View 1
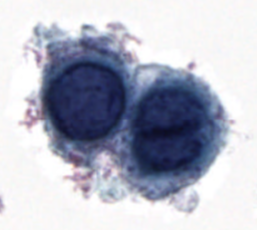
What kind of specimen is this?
Cervical cytology, Papanicolaou stain.
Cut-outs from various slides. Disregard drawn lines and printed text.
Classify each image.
The finding here is cell(s) infected with herpes simplex virus (HSV).
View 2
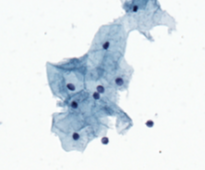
Interpretation: Gardnerella vaginalis.